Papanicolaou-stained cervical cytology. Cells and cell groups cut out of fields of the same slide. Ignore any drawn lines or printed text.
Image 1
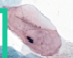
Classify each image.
This shows superficial squamous cell(s).
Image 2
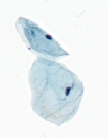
The finding here is superficial squamous cell(s).
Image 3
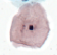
Seen here: superficial squamous cell(s) (category: normal cellular component).
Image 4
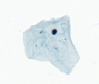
Seen here: superficial squamous cell(s) (category: normal cellular component).
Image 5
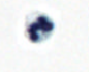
The finding here is polymorphonuclear neutrophil(s).